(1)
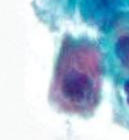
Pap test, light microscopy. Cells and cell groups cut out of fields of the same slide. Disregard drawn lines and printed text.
Finding: low-grade squamous intraepithelial lesion (LSIL)
Category: epithelial cell abnormality, squamous
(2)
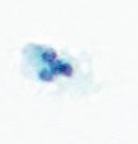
Finding: polymorphonuclear neutrophil(s)
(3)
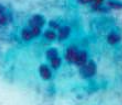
Finding: polymorphonuclear neutrophil(s)